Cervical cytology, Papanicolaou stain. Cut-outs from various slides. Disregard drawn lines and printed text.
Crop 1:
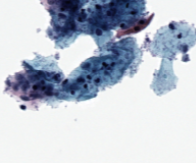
{"finding": "Gardnerella vaginalis", "category": "organism"}
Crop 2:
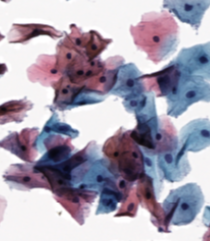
{"finding": "superficial squamous cell(s)", "category": "normal cellular component"}
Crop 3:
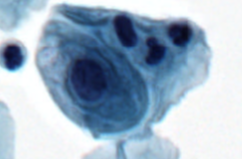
{"finding": "squamous metaplasia", "category": "non-neoplastic finding"}
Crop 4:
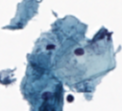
{"finding": "Gardnerella vaginalis", "category": "organism"}
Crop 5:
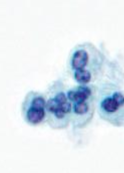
{"finding": "neutrophil(s)"}